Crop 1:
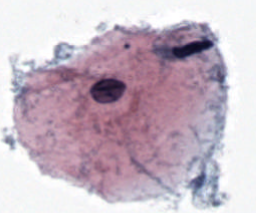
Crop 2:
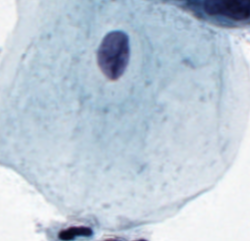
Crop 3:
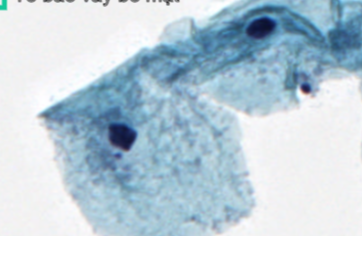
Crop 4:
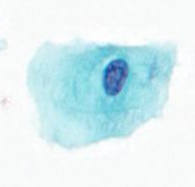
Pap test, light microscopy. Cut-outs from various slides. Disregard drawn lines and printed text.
Crop 1: superficial squamous cell(s)
Crop 2: intermediate squamous cell(s)
Crop 3: superficial squamous cell(s)
Crop 4: intermediate squamous cell(s)